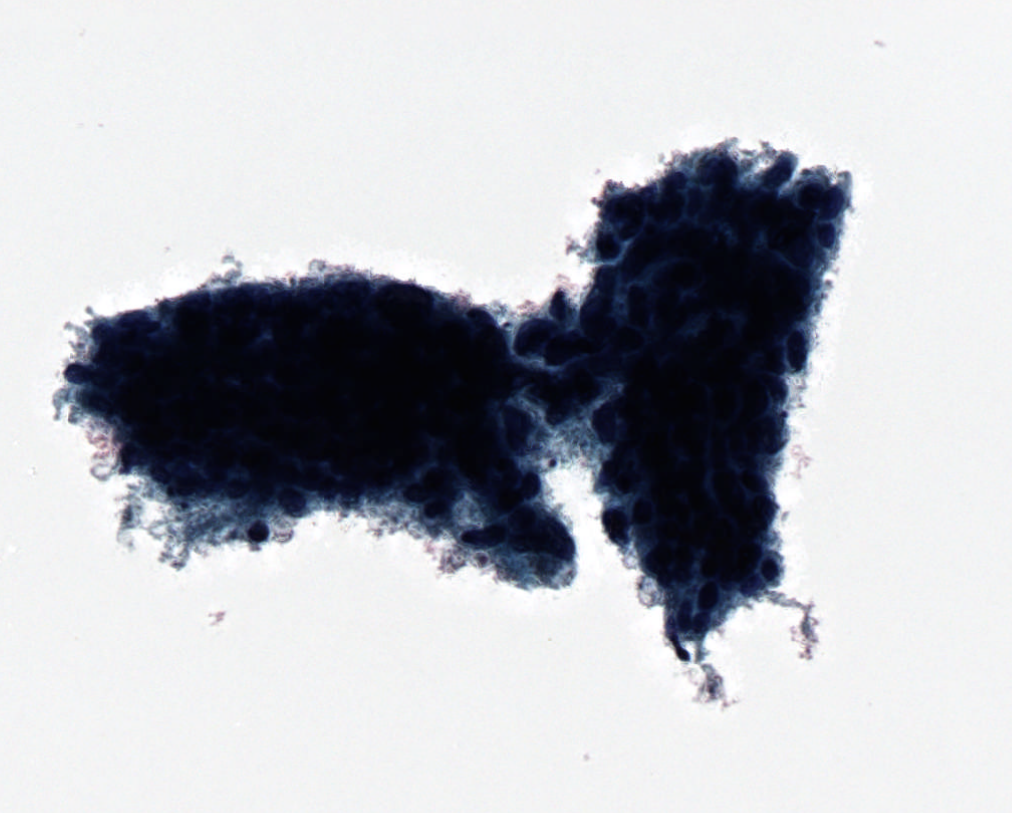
Pap test, light microscopy.
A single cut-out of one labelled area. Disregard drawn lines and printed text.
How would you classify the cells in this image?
Seen here: atypical glandular cells, not otherwise specified (AGC-NOS) (category: epithelial cell abnormality, glandular).